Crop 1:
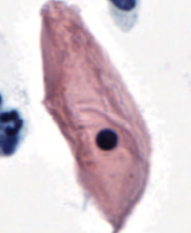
Cervical cytology, Papanicolaou stain.
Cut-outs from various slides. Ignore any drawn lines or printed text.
Finding: superficial squamous cell(s)
Category: normal cellular component
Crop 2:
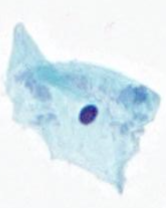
Finding: intermediate squamous cell(s)
Category: normal cellular component